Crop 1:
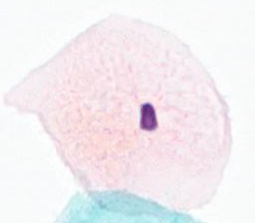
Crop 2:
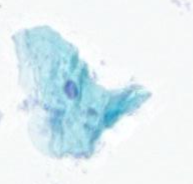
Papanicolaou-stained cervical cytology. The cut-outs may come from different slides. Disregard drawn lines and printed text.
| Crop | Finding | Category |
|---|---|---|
| 1 | superficial squamous cell(s) | normal cellular component |
| 2 | superficial squamous cell(s) | normal cellular component |